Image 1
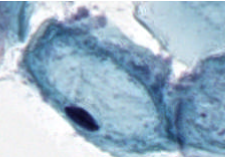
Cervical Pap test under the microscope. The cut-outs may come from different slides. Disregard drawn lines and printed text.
Finding: intermediate squamous cell(s)
Category: normal cellular component
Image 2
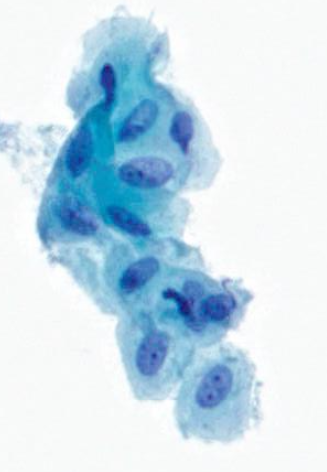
Finding: parabasal cell(s)
Category: normal cellular component
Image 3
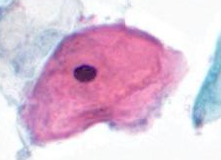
Finding: superficial squamous cell(s)
Category: normal cellular component
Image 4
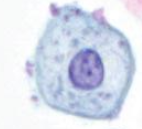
Finding: Gardnerella vaginalis (shift in flora suggestive of bacterial vaginosis)
Category: organism